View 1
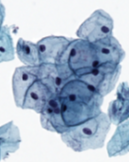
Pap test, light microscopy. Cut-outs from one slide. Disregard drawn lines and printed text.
{"finding": "pregnancy-associated change", "category": "non-neoplastic finding"}
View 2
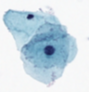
{"finding": "intermediate squamous cell(s)", "category": "normal cellular component"}
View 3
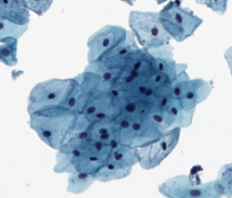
{"finding": "intermediate squamous cell(s)", "category": "normal cellular component"}